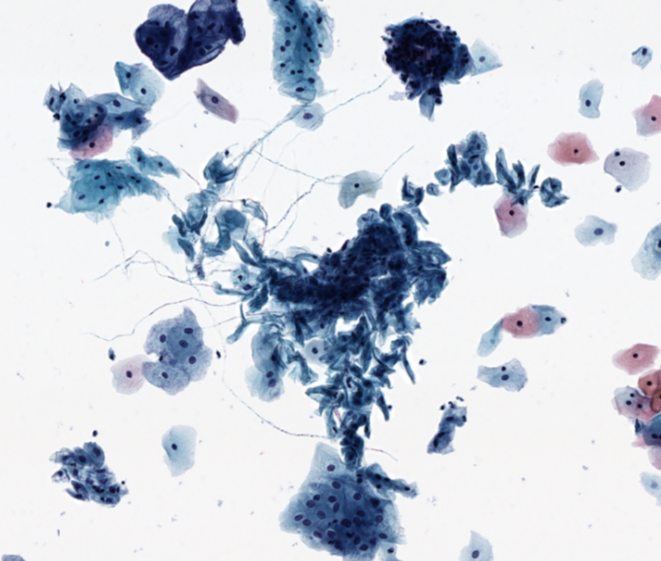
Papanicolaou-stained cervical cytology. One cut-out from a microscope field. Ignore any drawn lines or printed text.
Finding: fungal organisms morphologically consistent with Candida spp.
Category: organism